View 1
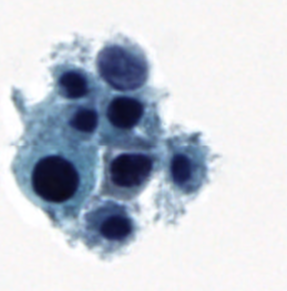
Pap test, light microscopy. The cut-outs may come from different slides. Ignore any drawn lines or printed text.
This shows HSIL.
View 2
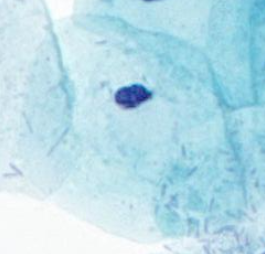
Interpretation: superficial squamous cell(s).